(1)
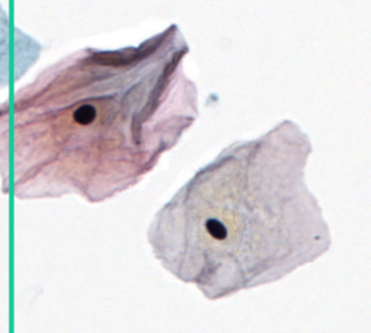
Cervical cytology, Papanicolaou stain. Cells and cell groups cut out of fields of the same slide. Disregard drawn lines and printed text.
Read as superficial squamous cell(s).
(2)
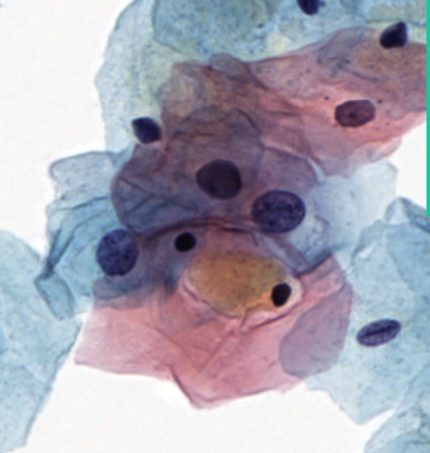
Atypical squamous cells of undetermined significance (ASC-US). Category: epithelial cell abnormality, squamous.